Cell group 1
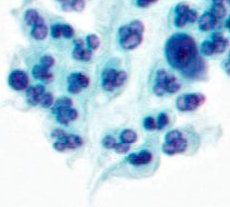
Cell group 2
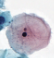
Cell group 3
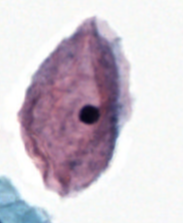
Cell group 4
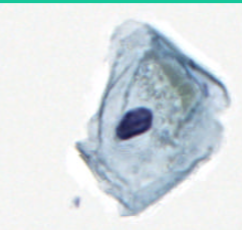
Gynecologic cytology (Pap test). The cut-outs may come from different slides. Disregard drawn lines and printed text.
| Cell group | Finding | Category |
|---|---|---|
| 1 | neutrophil(s) | - |
| 2 | superficial squamous cell(s) | normal cellular component |
| 3 | superficial squamous cell(s) | normal cellular component |
| 4 | intermediate squamous cell(s) | normal cellular component |